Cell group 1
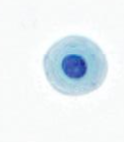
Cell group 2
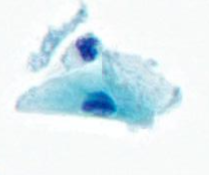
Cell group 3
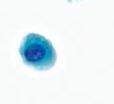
Papanicolaou-stained cervical cytology.
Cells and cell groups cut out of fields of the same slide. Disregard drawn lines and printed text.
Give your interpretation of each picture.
Cell group 1: parabasal cell(s)
Cell group 2: intermediate squamous cell(s)
Cell group 3: squamous metaplasia